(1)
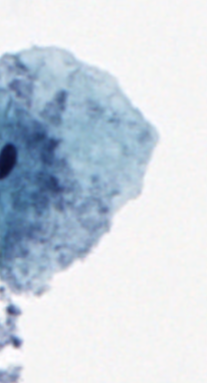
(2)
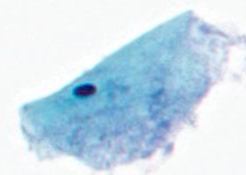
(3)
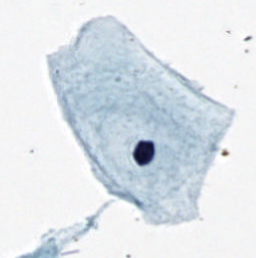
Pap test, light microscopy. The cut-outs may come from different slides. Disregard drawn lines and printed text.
Image 1: shift in flora suggestive of bacterial vaginosis
Image 2: superficial squamous cell(s)
Image 3: superficial squamous cell(s)